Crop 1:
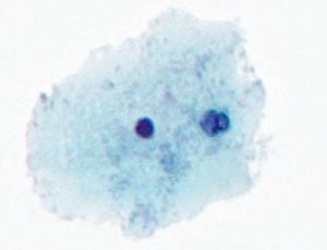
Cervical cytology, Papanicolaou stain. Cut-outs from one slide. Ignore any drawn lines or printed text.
Read as superficial squamous cell(s).
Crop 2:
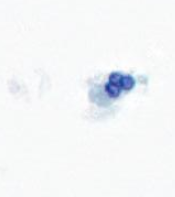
Interpretation: neutrophil(s).
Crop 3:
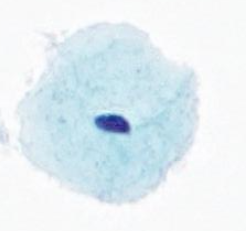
Read as superficial squamous cell(s).
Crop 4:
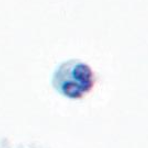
Read as neutrophil(s).